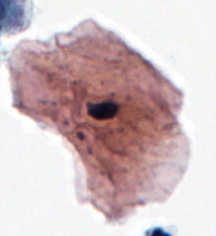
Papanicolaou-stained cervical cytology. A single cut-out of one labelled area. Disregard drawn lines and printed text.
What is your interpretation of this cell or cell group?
Superficial squamous cell(s). Category: normal cellular component.